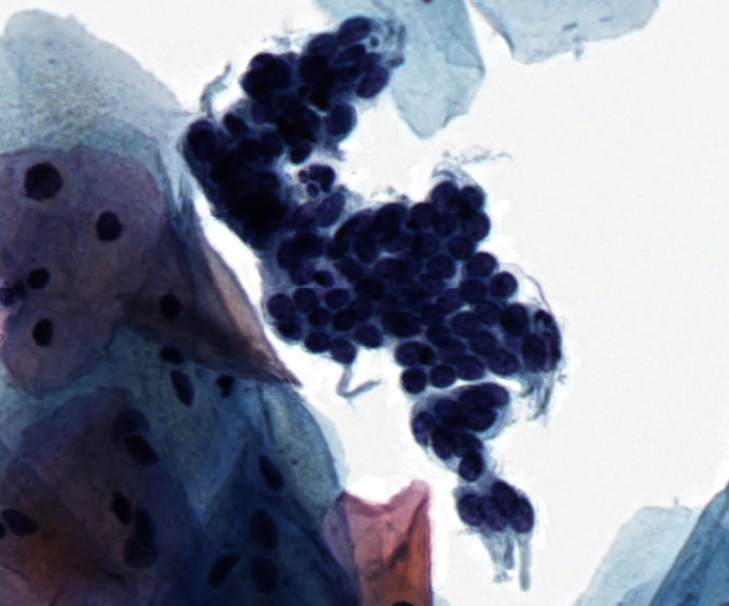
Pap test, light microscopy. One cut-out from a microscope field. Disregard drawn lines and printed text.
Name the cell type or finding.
Read as endocervical glandular cell(s).